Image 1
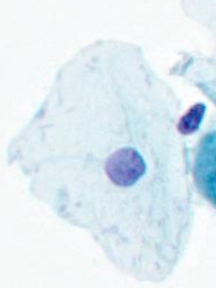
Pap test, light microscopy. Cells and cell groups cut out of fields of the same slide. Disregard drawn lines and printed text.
Seen here: intermediate squamous cell(s) (category: normal cellular component).
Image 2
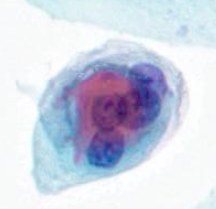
The finding here is keratotic change.
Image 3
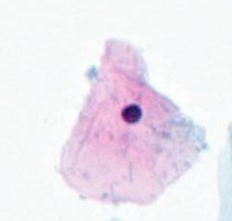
Interpretation: superficial squamous cell(s).
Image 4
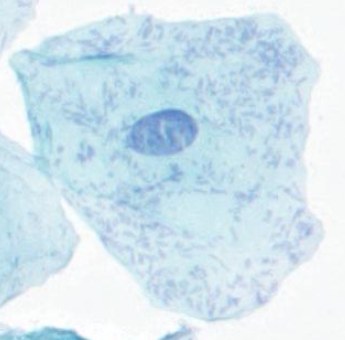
Seen here: intermediate squamous cell(s) (category: normal cellular component).
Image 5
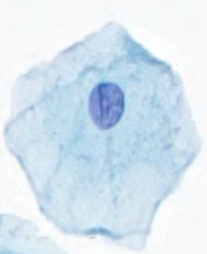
The finding here is intermediate squamous cell(s).